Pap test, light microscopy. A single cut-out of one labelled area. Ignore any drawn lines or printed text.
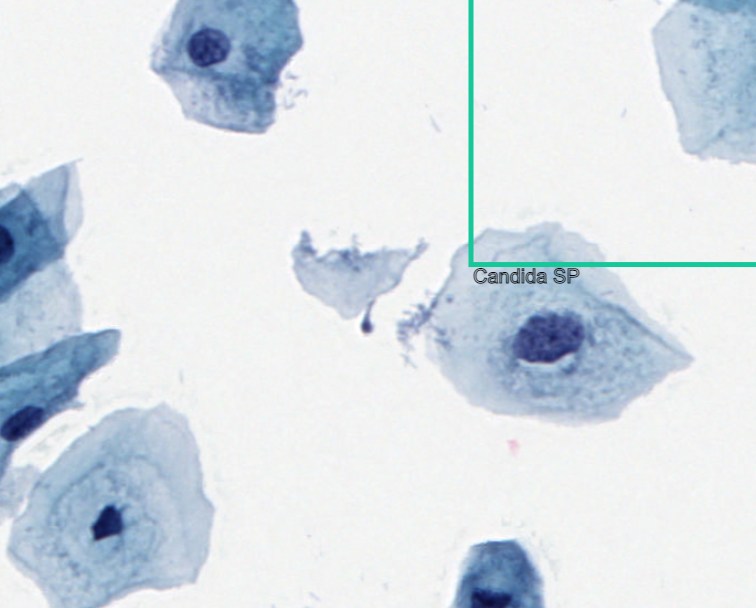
Seen here: intermediate squamous cell(s) (category: normal cellular component).